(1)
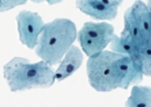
Cervical cytology, Papanicolaou stain.
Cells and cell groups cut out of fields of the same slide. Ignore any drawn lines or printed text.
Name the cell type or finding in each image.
This shows intermediate squamous cell(s).
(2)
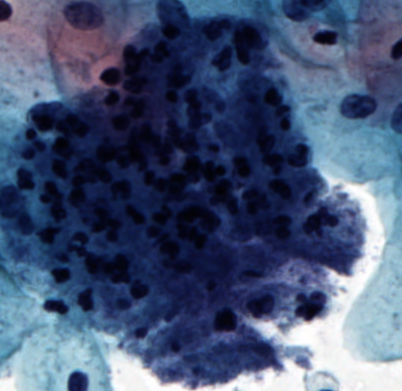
This shows polymorphonuclear neutrophil(s).
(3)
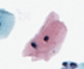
Read as superficial squamous cell(s).
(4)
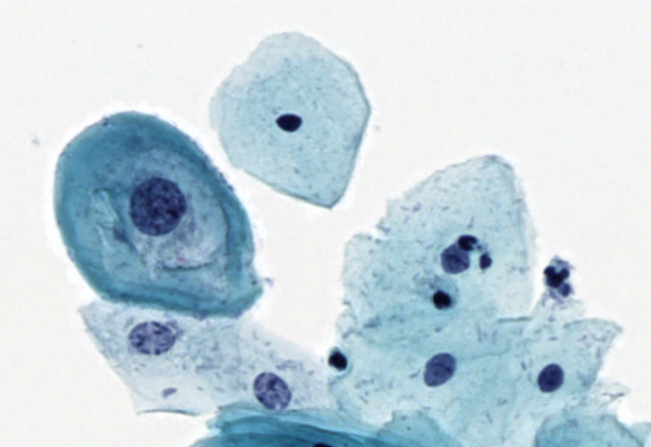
The finding here is intermediate squamous cell(s).
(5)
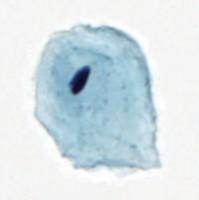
Read as superficial squamous cell(s).